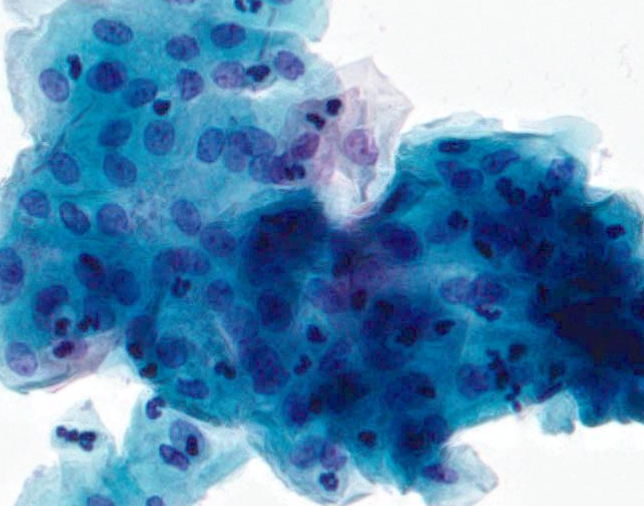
Cervical Pap test under the microscope.
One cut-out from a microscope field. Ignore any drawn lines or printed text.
Interpretation: intermediate squamous cell(s).